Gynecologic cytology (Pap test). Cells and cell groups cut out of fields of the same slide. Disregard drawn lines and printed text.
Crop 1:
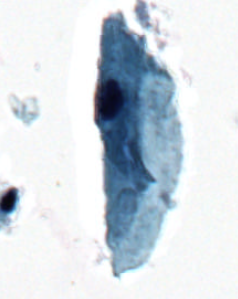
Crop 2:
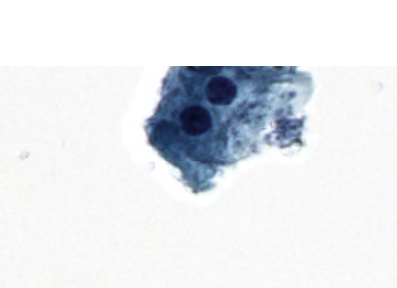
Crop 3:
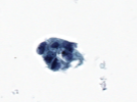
Crop 1: intermediate squamous cell(s)
Crop 2: squamous metaplasia
Crop 3: atypical glandular cells, not otherwise specified (AGC-NOS)